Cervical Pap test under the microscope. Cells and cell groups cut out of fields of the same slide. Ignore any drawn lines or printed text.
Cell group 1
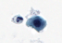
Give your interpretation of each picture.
Squamous metaplasia. Category: non-neoplastic finding.
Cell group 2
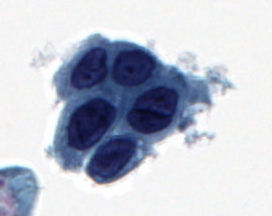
The finding here is high-grade squamous intraepithelial lesion (HSIL).
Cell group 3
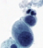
Interpretation: high-grade squamous intraepithelial lesion (HSIL).
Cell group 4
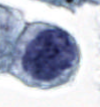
Read as high-grade squamous intraepithelial lesion (HSIL).
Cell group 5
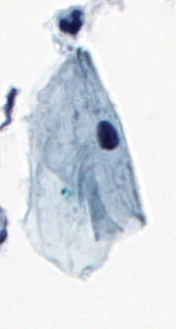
Interpretation: superficial squamous cell(s).